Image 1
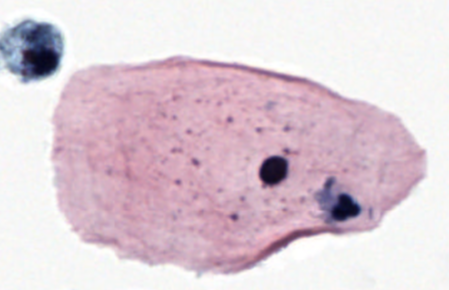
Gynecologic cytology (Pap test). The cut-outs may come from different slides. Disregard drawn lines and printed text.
{"finding": "superficial squamous cell(s)", "category": "normal cellular component"}
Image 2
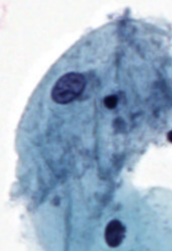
{"finding": "intermediate squamous cell(s)", "category": "normal cellular component"}
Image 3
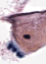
{"finding": "superficial squamous cell(s)", "category": "normal cellular component"}
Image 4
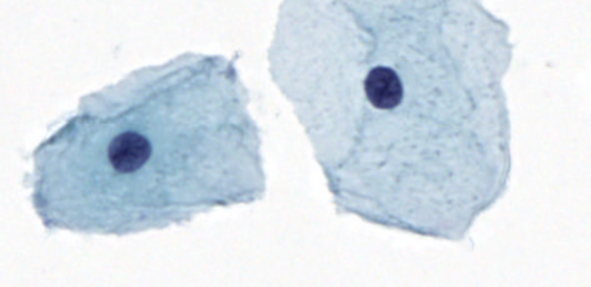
{"finding": "intermediate squamous cell(s)", "category": "normal cellular component"}
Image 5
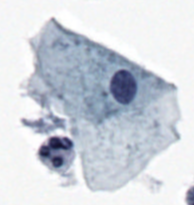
{"finding": "intermediate squamous cell(s)", "category": "normal cellular component"}
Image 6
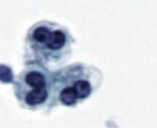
{"finding": "neutrophil(s)"}